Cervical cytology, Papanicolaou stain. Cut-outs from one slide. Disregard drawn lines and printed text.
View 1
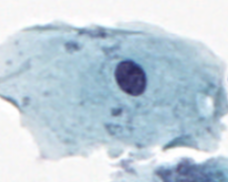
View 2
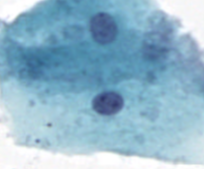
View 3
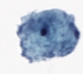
View 1: intermediate squamous cell(s)
View 2: intermediate squamous cell(s)
View 3: Gardnerella vaginalis (shift in flora suggestive of bacterial vaginosis)